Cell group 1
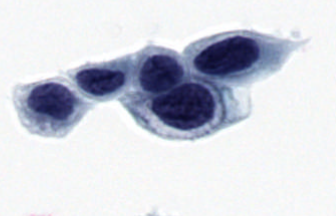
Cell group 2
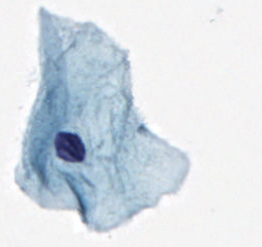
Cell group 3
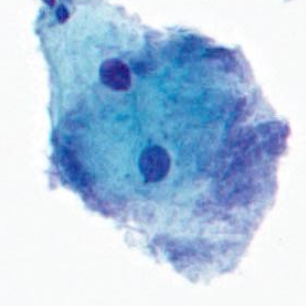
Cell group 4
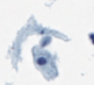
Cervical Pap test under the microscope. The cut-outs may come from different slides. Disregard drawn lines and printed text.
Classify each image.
Cell group 1: HSIL
Cell group 2: intermediate squamous cell(s)
Cell group 3: Gardnerella vaginalis
Cell group 4: Trichomonas vaginalis